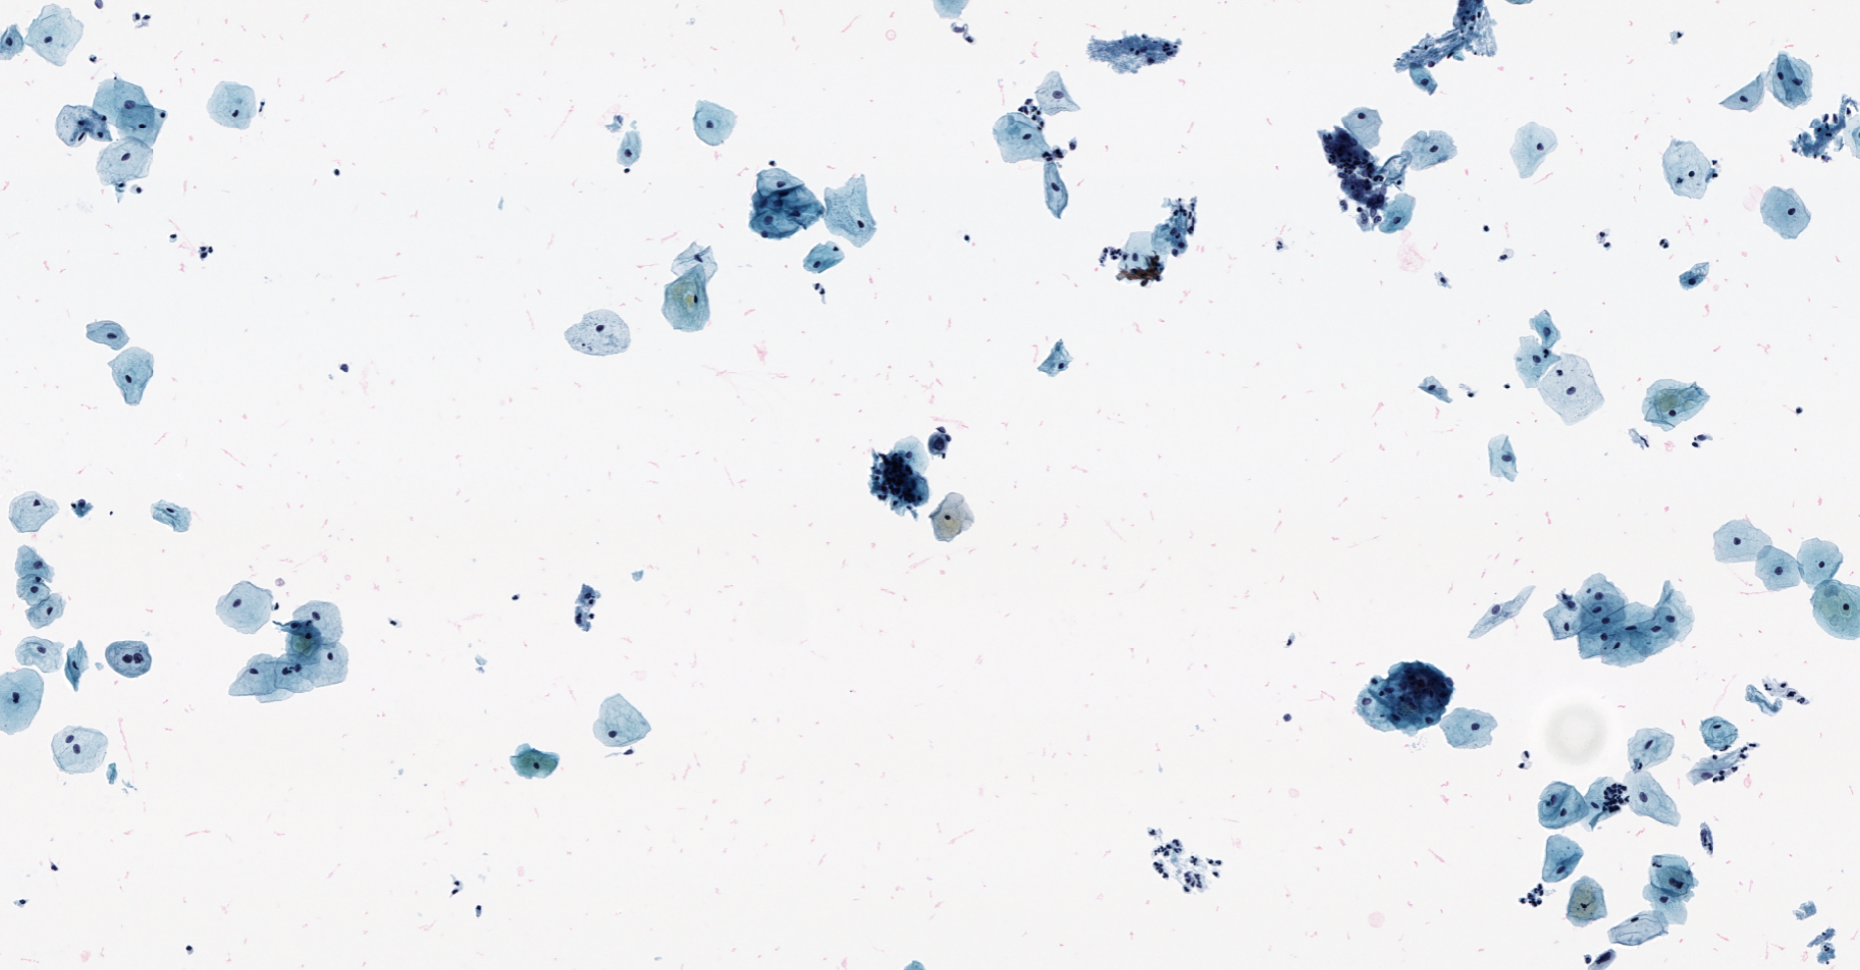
Gynecologic cytology (Pap test).
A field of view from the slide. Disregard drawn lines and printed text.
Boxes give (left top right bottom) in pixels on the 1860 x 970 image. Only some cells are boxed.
- (878 410 994 477): atypical squamous cells, cannot exclude HSIL (ASC-H)
- (898 480 1027 576): pregnancy-associated change